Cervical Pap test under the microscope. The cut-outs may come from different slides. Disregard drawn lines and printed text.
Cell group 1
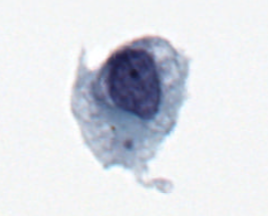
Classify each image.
This shows high-grade squamous intraepithelial lesion (HSIL).
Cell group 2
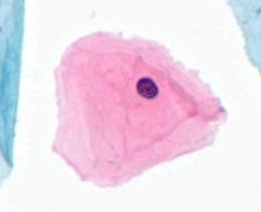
Superficial squamous cell(s). Category: normal cellular component.
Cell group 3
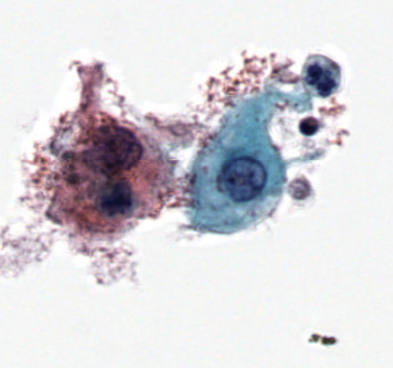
The finding here is squamous cell carcinoma.
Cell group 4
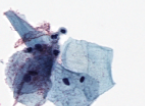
Intermediate squamous cell(s). Category: normal cellular component.
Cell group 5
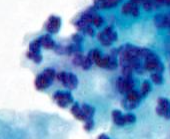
The finding here is polymorphonuclear neutrophil(s).